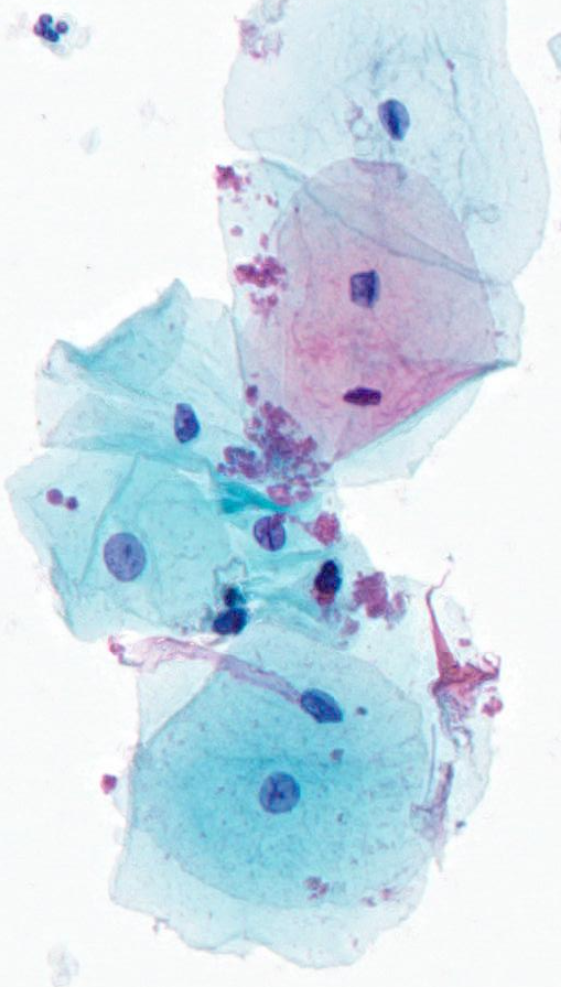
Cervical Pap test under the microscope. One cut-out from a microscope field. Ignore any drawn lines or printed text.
Interpretation: intermediate squamous cell(s).